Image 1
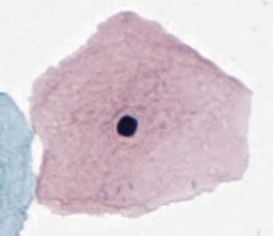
Cervical cytology, Papanicolaou stain.
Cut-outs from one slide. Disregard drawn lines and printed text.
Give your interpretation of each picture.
The finding here is superficial squamous cell(s).
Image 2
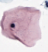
Superficial squamous cell(s).
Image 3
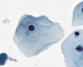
Seen here: superficial squamous cell(s) (category: normal cellular component).
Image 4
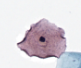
Interpretation: superficial squamous cell(s).
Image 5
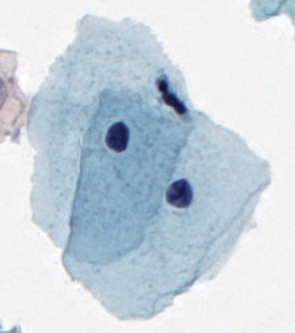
Intermediate squamous cell(s). Category: normal cellular component.